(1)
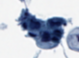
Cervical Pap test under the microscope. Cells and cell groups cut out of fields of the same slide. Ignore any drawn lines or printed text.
Seen here: parabasal cell(s) (category: normal cellular component).
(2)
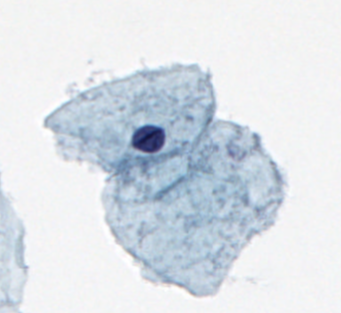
Superficial squamous cell(s).
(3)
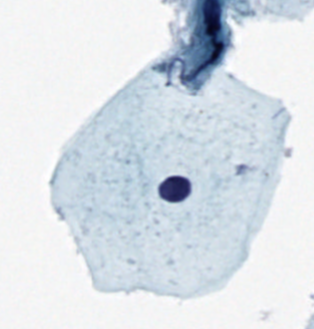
The finding here is superficial squamous cell(s).